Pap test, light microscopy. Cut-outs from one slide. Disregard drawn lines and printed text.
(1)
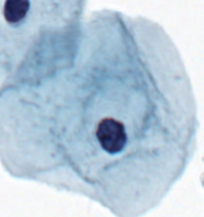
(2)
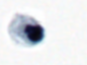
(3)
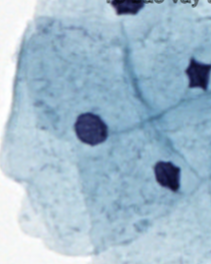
{"image_1": "intermediate squamous cell(s)", "image_2": "neutrophil(s)", "image_3": "intermediate squamous cell(s)"}